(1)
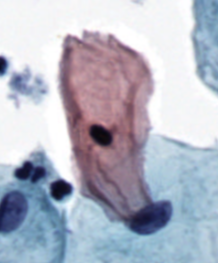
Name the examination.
Papanicolaou-stained cervical cytology.
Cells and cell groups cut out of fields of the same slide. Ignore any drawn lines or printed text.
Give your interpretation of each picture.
Superficial squamous cell(s). Category: normal cellular component.
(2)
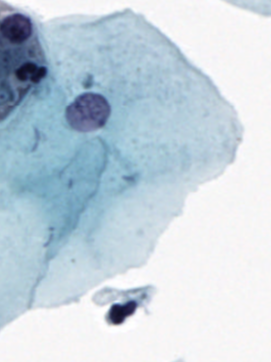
Intermediate squamous cell(s). Category: normal cellular component.
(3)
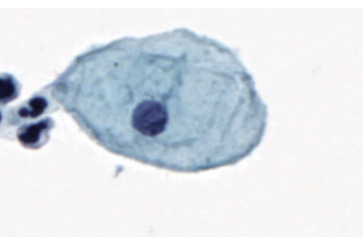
Intermediate squamous cell(s). Category: normal cellular component.
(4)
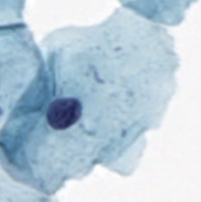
Intermediate squamous cell(s).
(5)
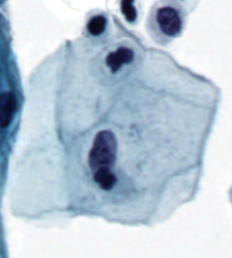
Intermediate squamous cell(s).